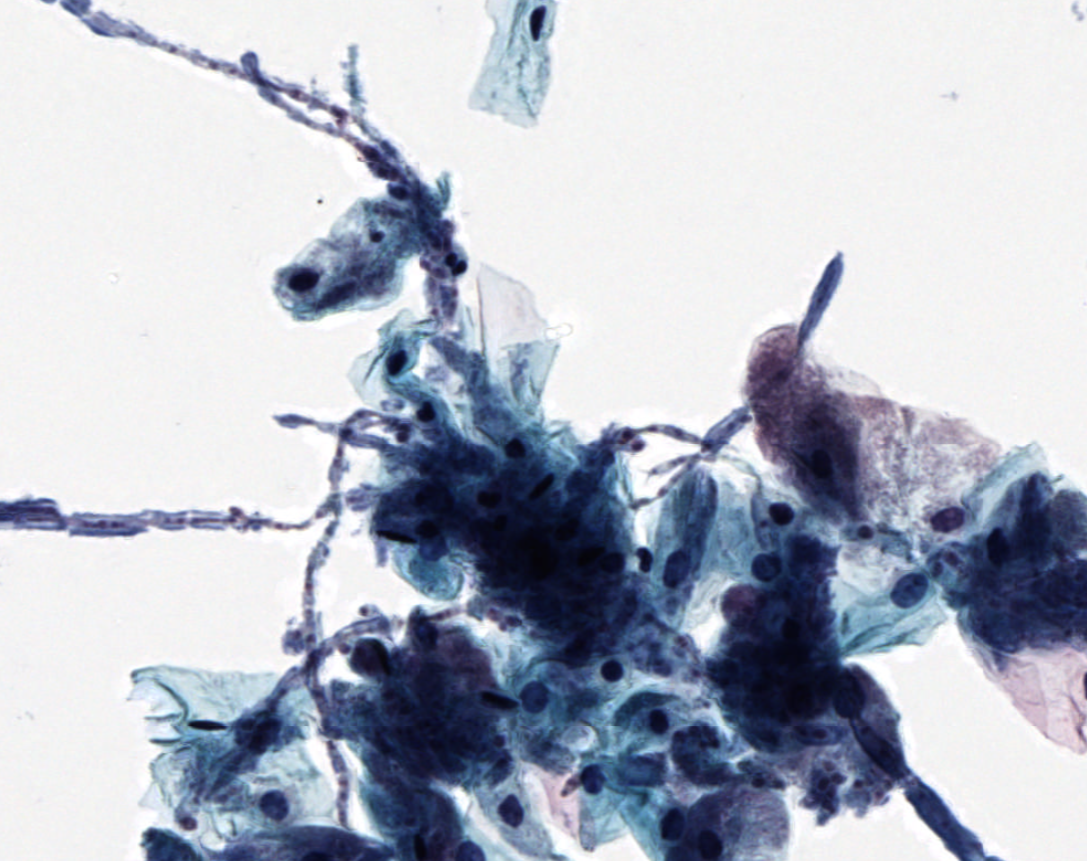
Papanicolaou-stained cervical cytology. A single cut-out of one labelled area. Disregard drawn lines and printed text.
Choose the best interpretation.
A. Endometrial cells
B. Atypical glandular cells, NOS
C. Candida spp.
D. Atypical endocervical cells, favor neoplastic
C. Candida spp.